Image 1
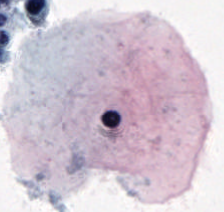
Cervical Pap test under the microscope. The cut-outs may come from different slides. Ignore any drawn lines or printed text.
Finding: superficial squamous cell(s)
Category: normal cellular component
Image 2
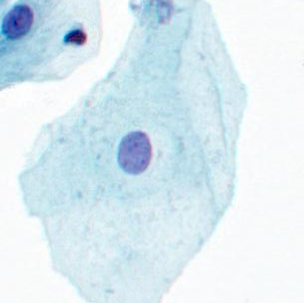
Finding: intermediate squamous cell(s)
Category: normal cellular component